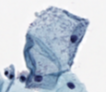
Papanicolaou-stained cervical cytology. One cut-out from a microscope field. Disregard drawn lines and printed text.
Read as Gardnerella vaginalis (shift in flora suggestive of bacterial vaginosis).